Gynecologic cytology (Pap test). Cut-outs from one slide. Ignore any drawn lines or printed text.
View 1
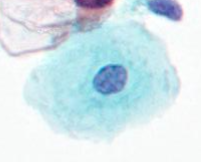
Interpretation: intermediate squamous cell(s).
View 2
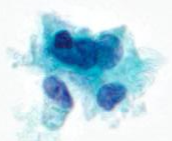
Endocervical cell(s).
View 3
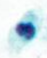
This shows neutrophil(s).
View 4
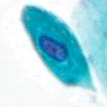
The finding here is squamous metaplasia.
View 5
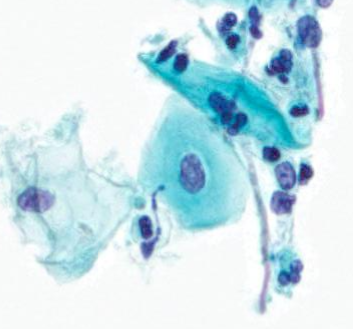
This shows fungal organisms morphologically consistent with Candida spp.
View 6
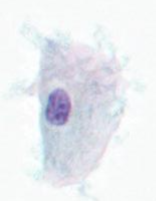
This shows keratotic change.
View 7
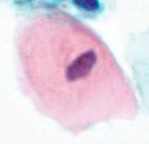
Superficial squamous cell(s). Category: normal cellular component.
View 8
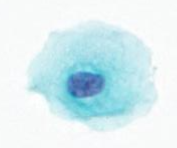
Seen here: intermediate squamous cell(s) (category: normal cellular component).